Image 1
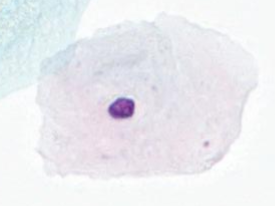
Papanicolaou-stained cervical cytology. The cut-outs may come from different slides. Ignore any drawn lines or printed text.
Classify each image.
This shows superficial squamous cell(s).
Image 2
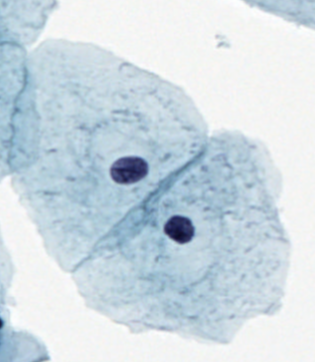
Seen here: intermediate squamous cell(s) (category: normal cellular component).
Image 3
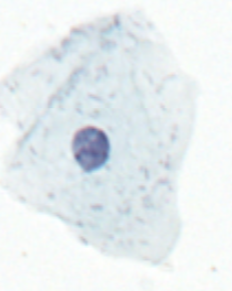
Seen here: intermediate squamous cell(s) (category: normal cellular component).
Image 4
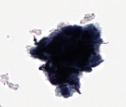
Read as high-grade squamous intraepithelial lesion (HSIL).
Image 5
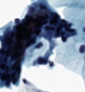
This shows polymorphonuclear neutrophil(s).
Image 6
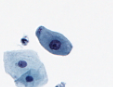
The finding here is parabasal cell(s).